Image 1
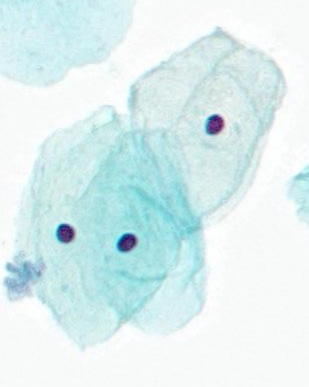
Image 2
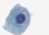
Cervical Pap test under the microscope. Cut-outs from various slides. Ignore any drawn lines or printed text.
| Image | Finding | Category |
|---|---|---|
| 1 | superficial squamous cell(s) | normal cellular component |
| 2 | squamous metaplasia | non-neoplastic finding |